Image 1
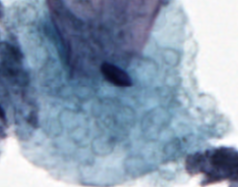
Cervical cytology, Papanicolaou stain.
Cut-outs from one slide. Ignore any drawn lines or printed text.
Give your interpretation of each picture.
The finding here is superficial squamous cell(s).
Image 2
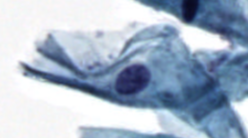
Interpretation: intermediate squamous cell(s).
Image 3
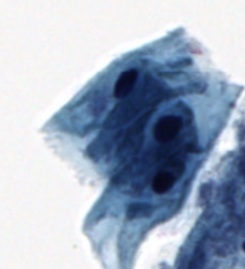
Read as intermediate squamous cell(s).
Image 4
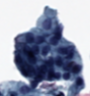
Endocervical cell(s).
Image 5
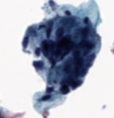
This shows endocervical cell(s).